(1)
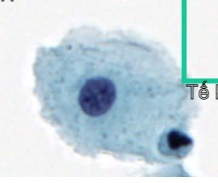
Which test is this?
Papanicolaou-stained cervical cytology.
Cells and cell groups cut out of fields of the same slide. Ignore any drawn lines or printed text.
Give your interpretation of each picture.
Intermediate squamous cell(s). Category: normal cellular component.
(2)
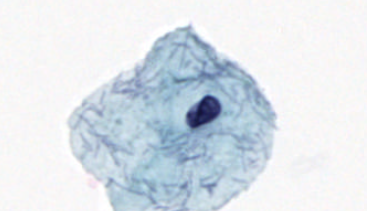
Intermediate squamous cell(s).